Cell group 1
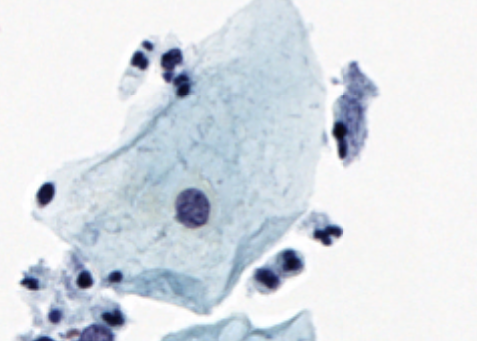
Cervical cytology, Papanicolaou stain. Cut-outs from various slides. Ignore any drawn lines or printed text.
Read as intermediate squamous cell(s).
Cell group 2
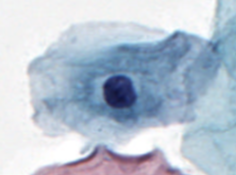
Intermediate squamous cell(s). Category: normal cellular component.
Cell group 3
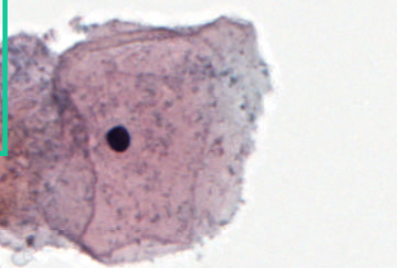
The finding here is superficial squamous cell(s).
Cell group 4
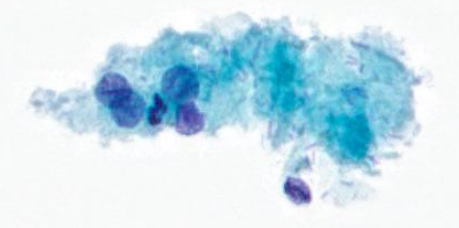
The finding here is intermediate squamous cell(s).
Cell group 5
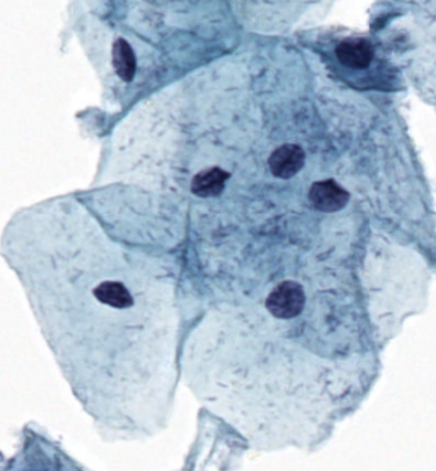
Interpretation: intermediate squamous cell(s).